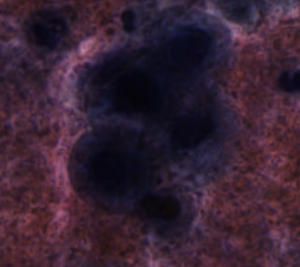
Pap test, light microscopy.
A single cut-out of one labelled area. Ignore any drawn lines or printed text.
Read as squamous cell carcinoma (SCC).